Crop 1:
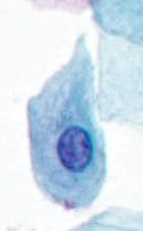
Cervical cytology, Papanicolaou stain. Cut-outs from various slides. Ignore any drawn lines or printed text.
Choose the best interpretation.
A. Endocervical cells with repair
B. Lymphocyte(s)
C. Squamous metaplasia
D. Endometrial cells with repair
C. Squamous metaplasia
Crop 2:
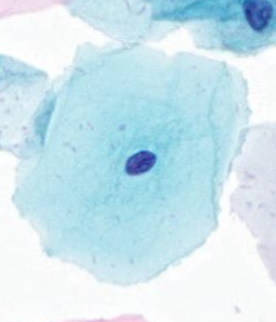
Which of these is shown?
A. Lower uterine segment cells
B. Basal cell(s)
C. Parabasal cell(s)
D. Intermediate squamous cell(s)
D. Intermediate squamous cell(s)